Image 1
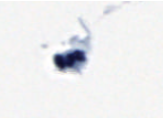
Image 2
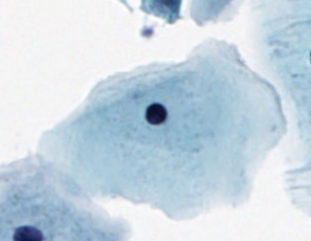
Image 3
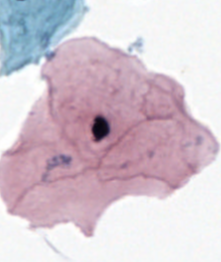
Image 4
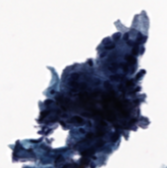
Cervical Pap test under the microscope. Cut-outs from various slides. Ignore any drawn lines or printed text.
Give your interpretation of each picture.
Image 1: neutrophil(s)
Image 2: superficial squamous cell(s)
Image 3: superficial squamous cell(s)
Image 4: endocervical cell(s)